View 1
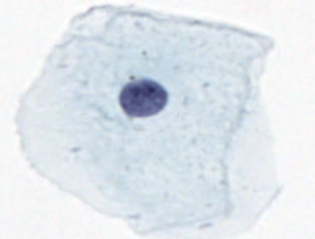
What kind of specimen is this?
Gynecologic cytology (Pap test).
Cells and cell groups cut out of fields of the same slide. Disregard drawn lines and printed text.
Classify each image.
Interpretation: intermediate squamous cell(s).
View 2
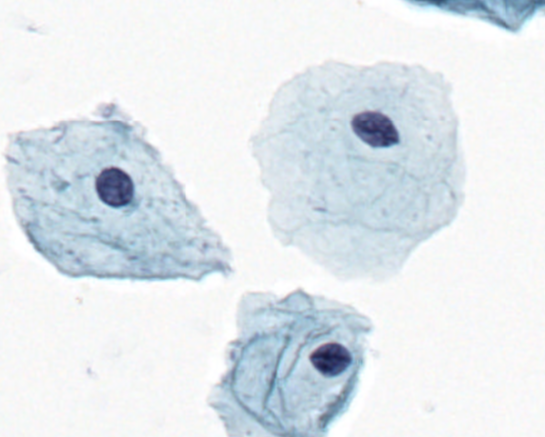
Intermediate squamous cell(s). Category: normal cellular component.